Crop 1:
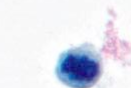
Pap test, light microscopy.
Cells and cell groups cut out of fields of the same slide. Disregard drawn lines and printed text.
HSIL.
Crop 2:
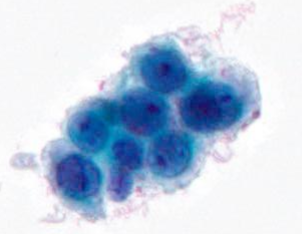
The finding here is HSIL.
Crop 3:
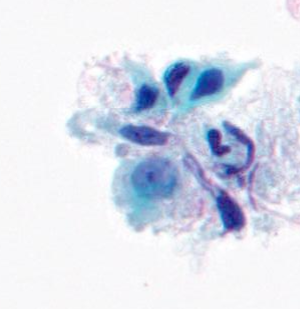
Squamous cell carcinoma (SCC). Category: epithelial cell abnormality, squamous.
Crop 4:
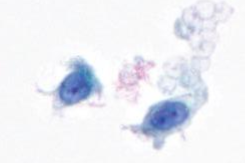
Interpretation: HSIL.
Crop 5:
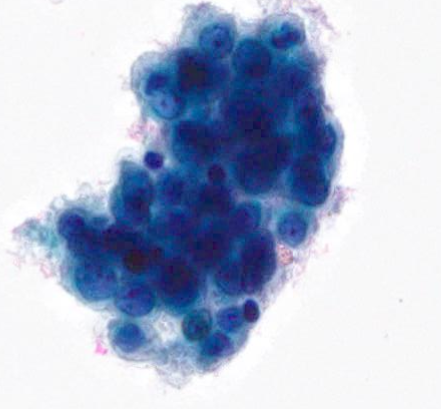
HSIL. Category: epithelial cell abnormality, squamous.
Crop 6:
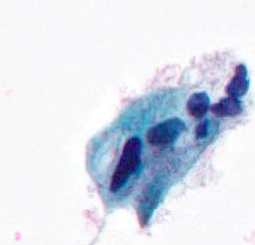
Read as squamous cell carcinoma (SCC).